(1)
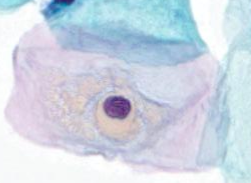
Pap test, light microscopy.
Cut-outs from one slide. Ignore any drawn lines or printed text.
Finding: superficial squamous cell(s)
Category: normal cellular component
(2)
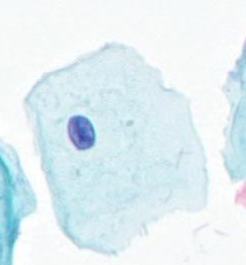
Finding: intermediate squamous cell(s)
Category: normal cellular component
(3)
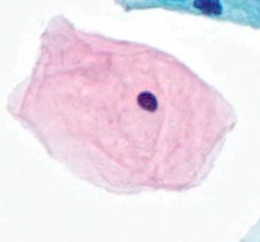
Finding: superficial squamous cell(s)
Category: normal cellular component
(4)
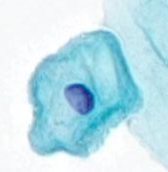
Finding: atypical squamous cells of undetermined significance (ASC-US)
Category: epithelial cell abnormality, squamous
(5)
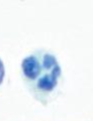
Finding: neutrophil(s)
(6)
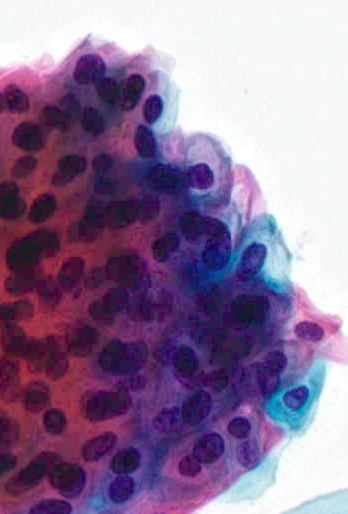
Finding: atypical squamous cells of undetermined significance (ASC-US)
Category: epithelial cell abnormality, squamous
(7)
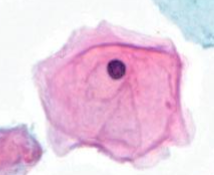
Finding: superficial squamous cell(s)
Category: normal cellular component
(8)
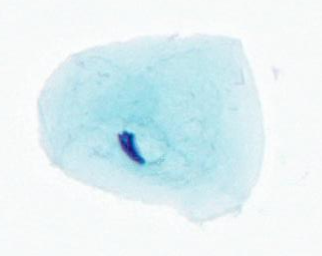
Finding: superficial squamous cell(s)
Category: normal cellular component